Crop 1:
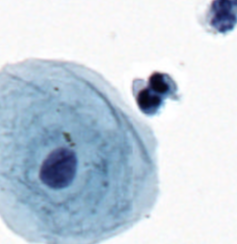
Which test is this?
Gynecologic cytology (Pap test).
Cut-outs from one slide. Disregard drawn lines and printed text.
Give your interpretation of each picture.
Seen here: intermediate squamous cell(s) (category: normal cellular component).
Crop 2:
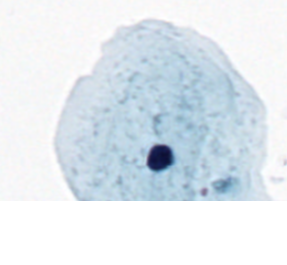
This shows superficial squamous cell(s).
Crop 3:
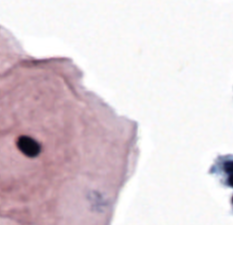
This shows superficial squamous cell(s).
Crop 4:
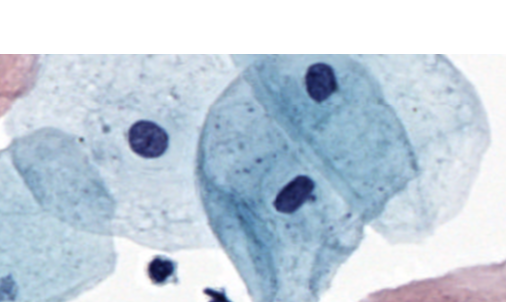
Intermediate squamous cell(s). Category: normal cellular component.
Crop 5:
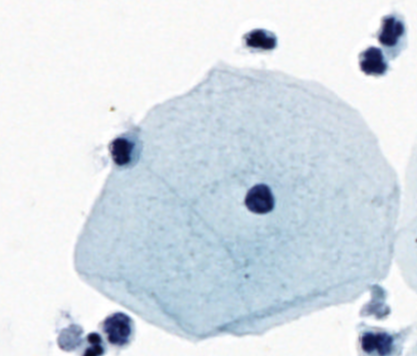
This shows superficial squamous cell(s).